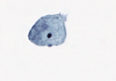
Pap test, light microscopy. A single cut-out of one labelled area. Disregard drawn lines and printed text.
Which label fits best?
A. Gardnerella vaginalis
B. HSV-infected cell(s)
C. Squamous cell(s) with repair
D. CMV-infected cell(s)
A. Gardnerella vaginalis